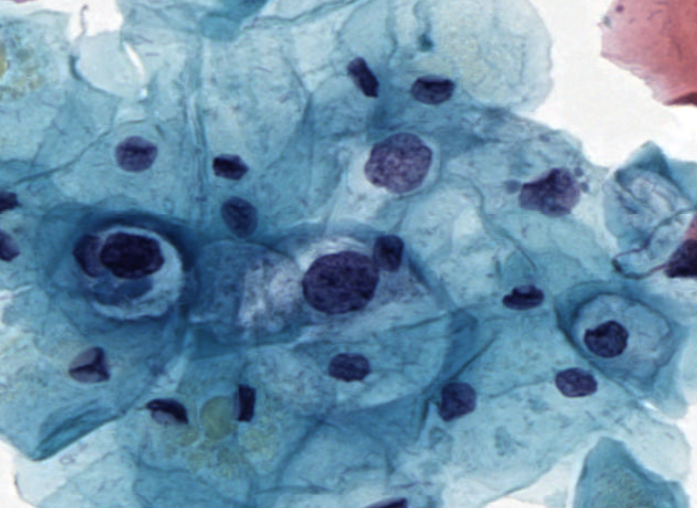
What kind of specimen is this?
Pap test, light microscopy.
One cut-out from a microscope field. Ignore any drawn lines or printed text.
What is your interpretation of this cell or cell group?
Read as LSIL.